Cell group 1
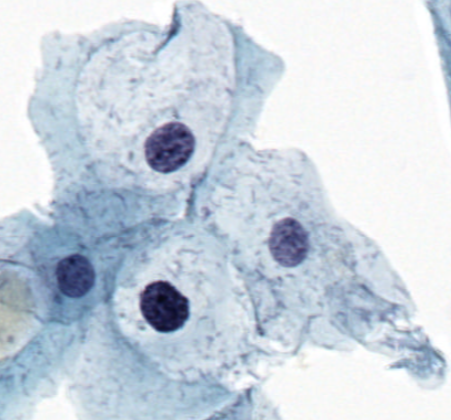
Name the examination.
Papanicolaou-stained cervical cytology.
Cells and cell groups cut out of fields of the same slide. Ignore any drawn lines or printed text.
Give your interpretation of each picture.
Read as ASC-US.
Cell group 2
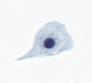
Interpretation: squamous metaplasia.